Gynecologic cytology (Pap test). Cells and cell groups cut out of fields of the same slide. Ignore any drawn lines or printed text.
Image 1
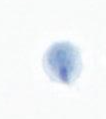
This shows Trichomonas vaginalis.
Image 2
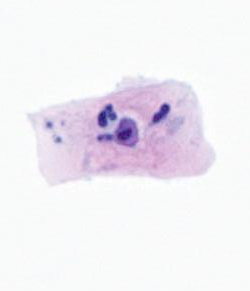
Keratotic change.
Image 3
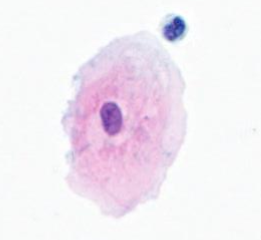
This shows superficial squamous cell(s).
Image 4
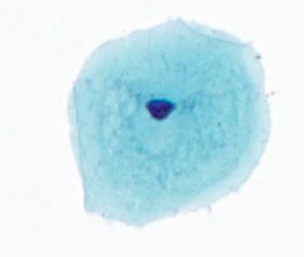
Read as superficial squamous cell(s).